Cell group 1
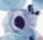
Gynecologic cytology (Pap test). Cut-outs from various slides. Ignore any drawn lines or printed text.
Finding: low-grade squamous intraepithelial lesion (LSIL)
Category: epithelial cell abnormality, squamous
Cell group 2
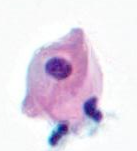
Finding: keratotic change
Category: non-neoplastic finding